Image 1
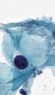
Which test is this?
Gynecologic cytology (Pap test).
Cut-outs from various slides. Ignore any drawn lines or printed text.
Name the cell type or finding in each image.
Atypical squamous cells of undetermined significance (ASC-US). Category: epithelial cell abnormality, squamous.
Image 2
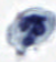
Read as neutrophil(s).
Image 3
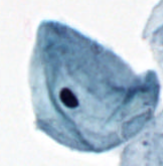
This shows superficial squamous cell(s).
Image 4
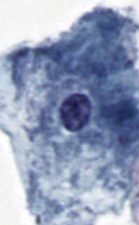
Seen here: Gardnerella vaginalis (shift in flora suggestive of bacterial vaginosis) (category: organism).